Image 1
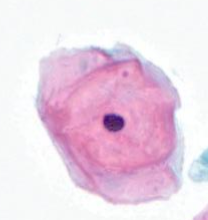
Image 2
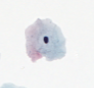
Cervical cytology, Papanicolaou stain.
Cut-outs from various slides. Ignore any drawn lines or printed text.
{"image_1": "superficial squamous cell(s)", "image_2": "superficial squamous cell(s)"}